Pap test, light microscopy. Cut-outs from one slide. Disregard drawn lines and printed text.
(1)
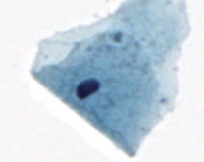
{"finding": "superficial squamous cell(s)", "category": "normal cellular component"}
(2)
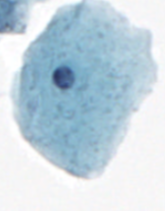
{"finding": "superficial squamous cell(s)", "category": "normal cellular component"}
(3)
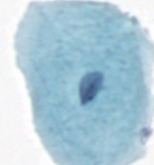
{"finding": "intermediate squamous cell(s)", "category": "normal cellular component"}
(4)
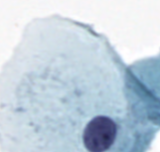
{"finding": "intermediate squamous cell(s)", "category": "normal cellular component"}
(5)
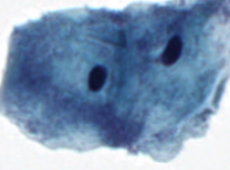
{"finding": "superficial squamous cell(s)", "category": "normal cellular component"}